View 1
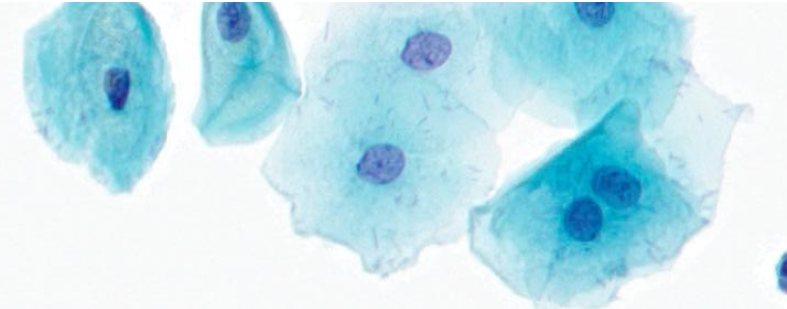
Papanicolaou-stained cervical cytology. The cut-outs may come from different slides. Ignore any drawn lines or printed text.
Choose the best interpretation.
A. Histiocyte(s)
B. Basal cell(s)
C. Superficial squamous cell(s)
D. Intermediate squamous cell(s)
D. Intermediate squamous cell(s)
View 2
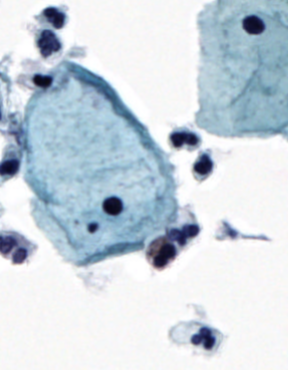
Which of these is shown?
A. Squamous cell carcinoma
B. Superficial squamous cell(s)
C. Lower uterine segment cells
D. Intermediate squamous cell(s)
B. Superficial squamous cell(s)